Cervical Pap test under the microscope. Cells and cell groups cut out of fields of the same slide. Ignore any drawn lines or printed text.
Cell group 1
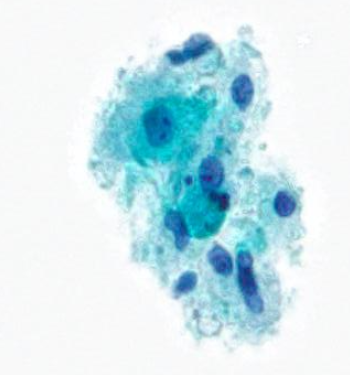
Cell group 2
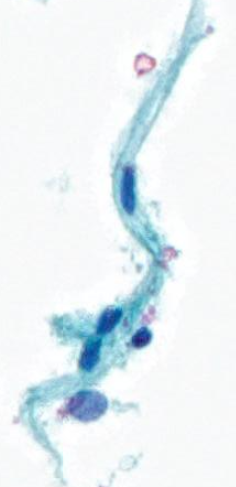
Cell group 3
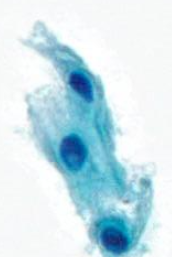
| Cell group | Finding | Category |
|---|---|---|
| 1 | squamous metaplasia | non-neoplastic finding |
| 2 | squamous metaplasia | non-neoplastic finding |
| 3 | squamous metaplasia | non-neoplastic finding |